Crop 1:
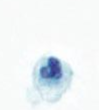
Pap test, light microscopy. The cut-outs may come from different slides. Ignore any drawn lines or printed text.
The finding here is polymorphonuclear neutrophil(s).
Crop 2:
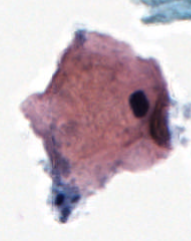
Superficial squamous cell(s). Category: normal cellular component.
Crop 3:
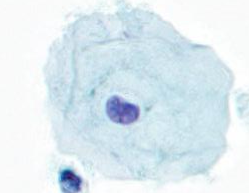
Intermediate squamous cell(s). Category: normal cellular component.